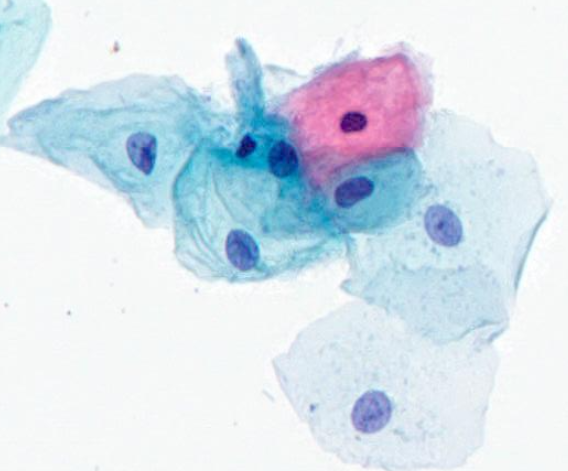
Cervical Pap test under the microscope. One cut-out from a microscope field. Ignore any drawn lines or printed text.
{"finding": "intermediate squamous cell(s)", "category": "normal cellular component"}